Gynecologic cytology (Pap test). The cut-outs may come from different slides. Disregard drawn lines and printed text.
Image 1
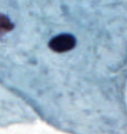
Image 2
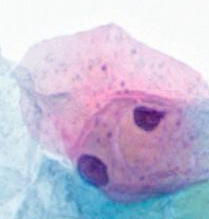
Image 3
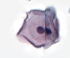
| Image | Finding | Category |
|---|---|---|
| 1 | superficial squamous cell(s) | normal cellular component |
| 2 | atypical squamous cells of undetermined significance (ASC-US) | epithelial cell abnormality, squamous |
| 3 | superficial squamous cell(s) | normal cellular component |